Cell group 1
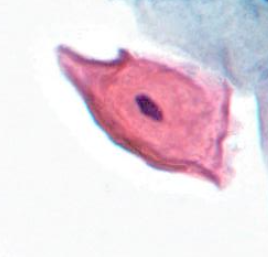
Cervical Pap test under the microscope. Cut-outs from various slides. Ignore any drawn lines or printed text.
Finding: superficial squamous cell(s)
Category: normal cellular component
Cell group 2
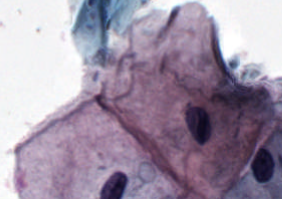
Finding: superficial squamous cell(s)
Category: normal cellular component
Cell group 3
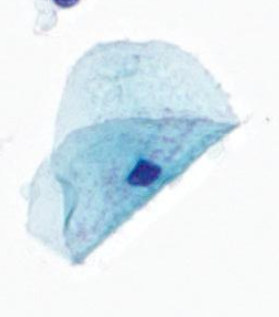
Finding: superficial squamous cell(s)
Category: normal cellular component
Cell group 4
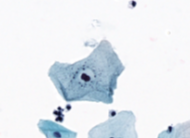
Finding: ASC-US
Category: epithelial cell abnormality, squamous
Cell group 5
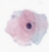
Finding: superficial squamous cell(s)
Category: normal cellular component